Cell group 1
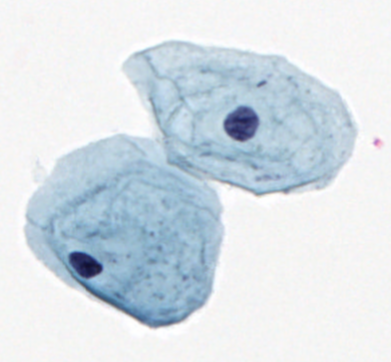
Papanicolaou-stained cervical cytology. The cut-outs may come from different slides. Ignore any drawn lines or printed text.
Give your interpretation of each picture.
This shows intermediate squamous cell(s).
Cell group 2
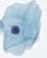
Interpretation: intermediate squamous cell(s).
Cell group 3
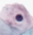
Seen here: superficial squamous cell(s) (category: normal cellular component).
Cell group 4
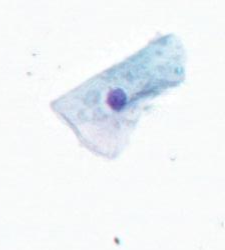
Interpretation: intermediate squamous cell(s).